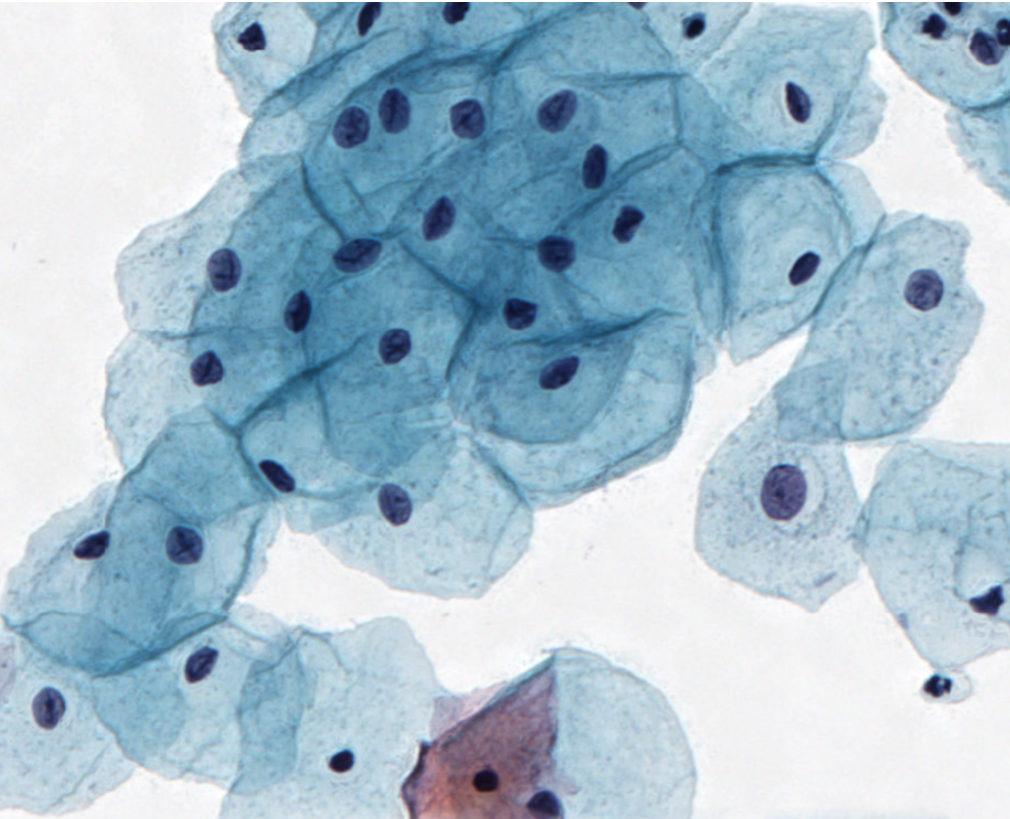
Papanicolaou-stained cervical cytology.
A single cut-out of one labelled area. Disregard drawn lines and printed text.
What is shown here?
Interpretation: intermediate squamous cell(s).